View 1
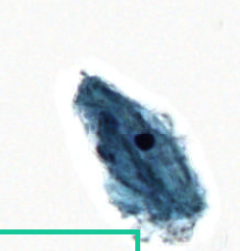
Gynecologic cytology (Pap test).
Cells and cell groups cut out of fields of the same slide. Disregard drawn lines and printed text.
This shows superficial squamous cell(s).
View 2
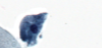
Squamous metaplasia. Category: non-neoplastic finding.
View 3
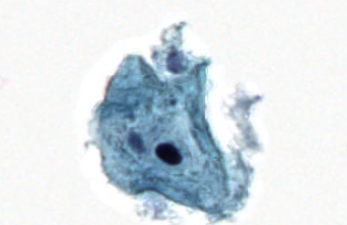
Superficial squamous cell(s).
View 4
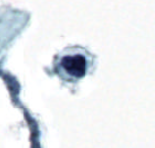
The finding here is polymorphonuclear neutrophil(s).
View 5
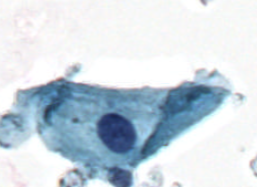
Interpretation: intermediate squamous cell(s).